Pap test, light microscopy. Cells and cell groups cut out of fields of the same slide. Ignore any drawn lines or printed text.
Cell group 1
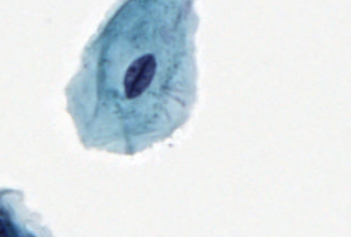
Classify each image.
Intermediate squamous cell(s).
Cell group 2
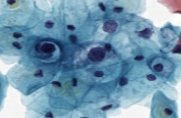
This shows LSIL.
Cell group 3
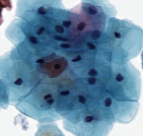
The finding here is intermediate squamous cell(s).
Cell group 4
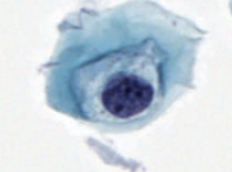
The finding here is LSIL.
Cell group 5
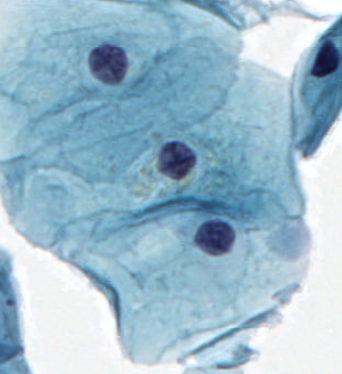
Read as intermediate squamous cell(s).
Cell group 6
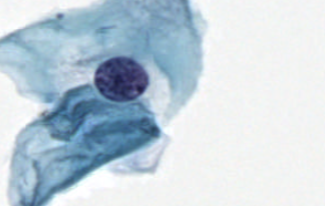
Atypical squamous cells, cannot exclude HSIL (ASC-H).